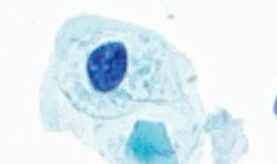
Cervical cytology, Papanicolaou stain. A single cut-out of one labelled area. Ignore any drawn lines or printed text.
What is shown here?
Interpretation: low-grade squamous intraepithelial lesion (LSIL).